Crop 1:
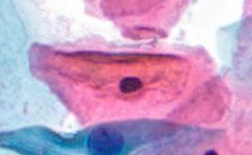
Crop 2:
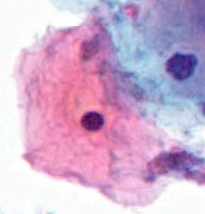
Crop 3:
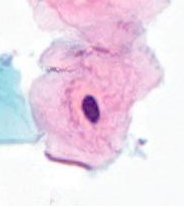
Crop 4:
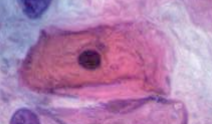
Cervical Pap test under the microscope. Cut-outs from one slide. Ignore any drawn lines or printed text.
Crop 1: superficial squamous cell(s)
Crop 2: superficial squamous cell(s)
Crop 3: superficial squamous cell(s)
Crop 4: ASC-US